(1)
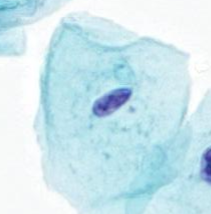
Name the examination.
Cervical cytology, Papanicolaou stain.
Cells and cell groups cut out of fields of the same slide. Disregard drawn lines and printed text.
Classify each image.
The finding here is intermediate squamous cell(s).
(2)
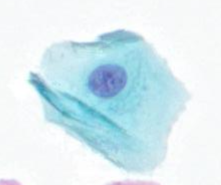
Intermediate squamous cell(s).
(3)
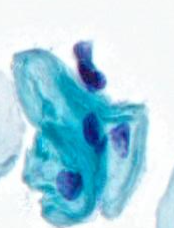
Read as ASC-US.
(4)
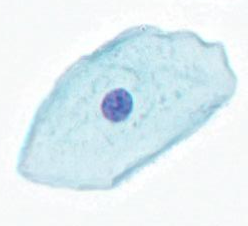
Seen here: intermediate squamous cell(s) (category: normal cellular component).
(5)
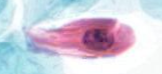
Seen here: ASC-US (category: epithelial cell abnormality, squamous).
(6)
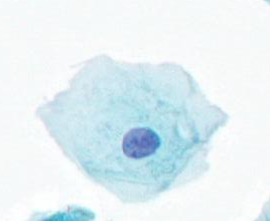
Interpretation: intermediate squamous cell(s).